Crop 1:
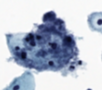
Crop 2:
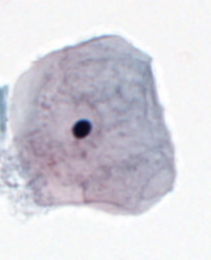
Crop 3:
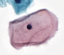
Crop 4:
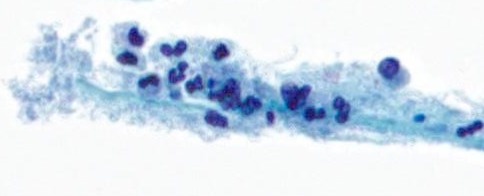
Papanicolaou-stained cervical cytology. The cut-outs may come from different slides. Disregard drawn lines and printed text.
Crop 1: Gardnerella vaginalis (shift in flora suggestive of bacterial vaginosis)
Crop 2: superficial squamous cell(s)
Crop 3: superficial squamous cell(s)
Crop 4: neutrophil(s)